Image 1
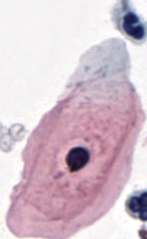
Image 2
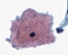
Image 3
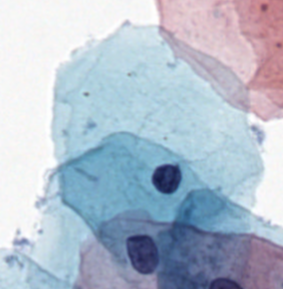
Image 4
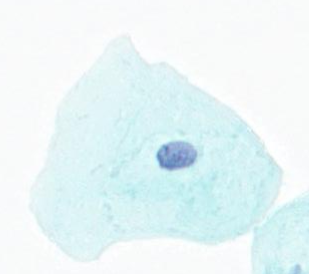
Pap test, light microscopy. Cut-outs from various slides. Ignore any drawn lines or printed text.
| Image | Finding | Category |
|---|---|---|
| 1 | superficial squamous cell(s) | normal cellular component |
| 2 | superficial squamous cell(s) | normal cellular component |
| 3 | intermediate squamous cell(s) | normal cellular component |
| 4 | intermediate squamous cell(s) | normal cellular component |